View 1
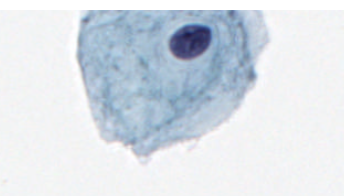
Papanicolaou-stained cervical cytology.
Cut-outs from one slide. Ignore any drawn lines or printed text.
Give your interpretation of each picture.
The finding here is intermediate squamous cell(s).
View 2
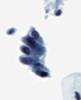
Interpretation: endocervical cell(s).
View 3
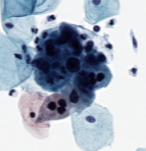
Interpretation: atypical squamous cells of undetermined significance (ASC-US).
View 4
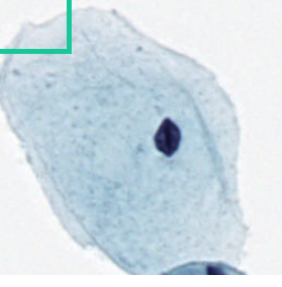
This shows intermediate squamous cell(s).